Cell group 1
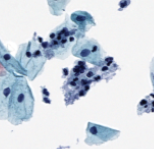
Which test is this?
Cervical Pap test under the microscope.
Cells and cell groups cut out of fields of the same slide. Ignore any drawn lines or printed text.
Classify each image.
This shows polymorphonuclear neutrophil(s).
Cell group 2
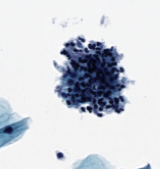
Interpretation: polymorphonuclear neutrophil(s).
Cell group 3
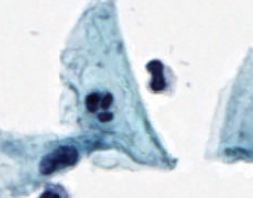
Interpretation: superficial squamous cell(s).